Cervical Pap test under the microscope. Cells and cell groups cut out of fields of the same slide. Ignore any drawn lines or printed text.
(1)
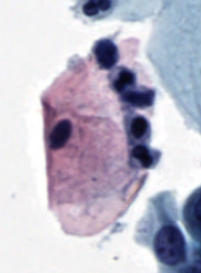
{"finding": "superficial squamous cell(s)", "category": "normal cellular component"}
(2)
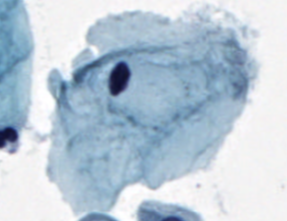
{"finding": "superficial squamous cell(s)", "category": "normal cellular component"}
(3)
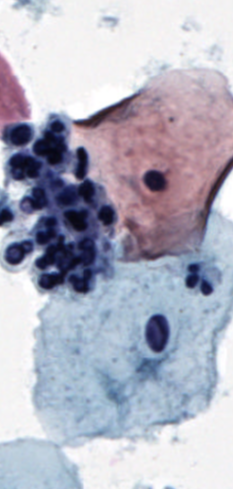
{"finding": "superficial squamous cell(s)", "category": "normal cellular component"}
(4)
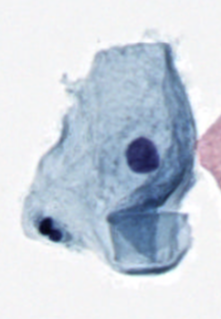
{"finding": "intermediate squamous cell(s)", "category": "normal cellular component"}